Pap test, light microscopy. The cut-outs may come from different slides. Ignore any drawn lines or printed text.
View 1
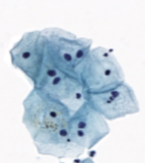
{"finding": "intermediate squamous cell(s)", "category": "normal cellular component"}
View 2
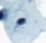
{"finding": "superficial squamous cell(s)", "category": "normal cellular component"}
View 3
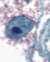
{"finding": "squamous metaplasia", "category": "non-neoplastic finding"}
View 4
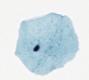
{"finding": "superficial squamous cell(s)", "category": "normal cellular component"}
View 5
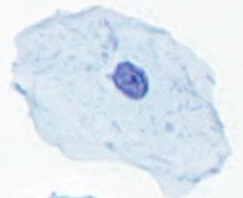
{"finding": "intermediate squamous cell(s)", "category": "normal cellular component"}
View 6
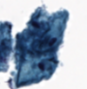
{"finding": "Gardnerella vaginalis", "category": "organism"}